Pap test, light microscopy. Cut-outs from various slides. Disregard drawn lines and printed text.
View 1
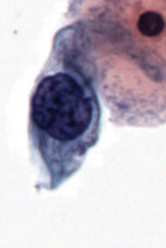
Finding: high-grade squamous intraepithelial lesion (HSIL)
Category: epithelial cell abnormality, squamous
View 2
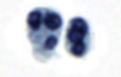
Finding: neutrophil(s)
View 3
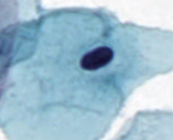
Finding: superficial squamous cell(s)
Category: normal cellular component
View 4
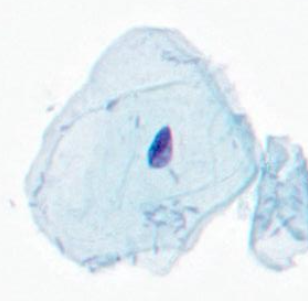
Finding: intermediate squamous cell(s)
Category: normal cellular component